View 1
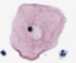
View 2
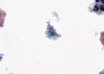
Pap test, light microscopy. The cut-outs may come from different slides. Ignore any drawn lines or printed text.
View 1: superficial squamous cell(s)
View 2: Trichomonas vaginalis